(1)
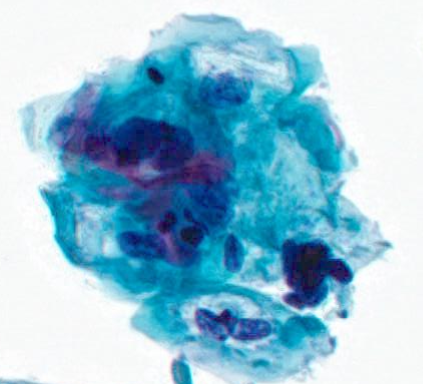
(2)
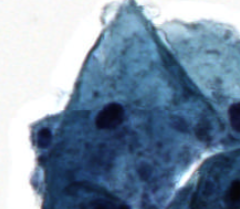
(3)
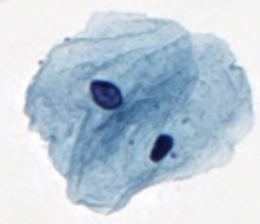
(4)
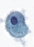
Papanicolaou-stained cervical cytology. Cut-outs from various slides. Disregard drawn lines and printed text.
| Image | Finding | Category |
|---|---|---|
| 1 | low-grade squamous intraepithelial lesion (LSIL) | epithelial cell abnormality, squamous |
| 2 | intermediate squamous cell(s) | normal cellular component |
| 3 | intermediate squamous cell(s) | normal cellular component |
| 4 | squamous metaplasia | non-neoplastic finding |